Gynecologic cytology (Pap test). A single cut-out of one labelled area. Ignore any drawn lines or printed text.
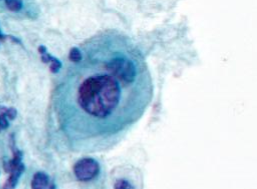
Low-grade squamous intraepithelial lesion (LSIL). Category: epithelial cell abnormality, squamous.